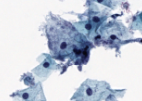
Pap test, light microscopy.
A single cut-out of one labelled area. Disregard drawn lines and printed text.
Finding: Gardnerella vaginalis
Category: organism